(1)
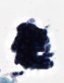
Cervical cytology, Papanicolaou stain.
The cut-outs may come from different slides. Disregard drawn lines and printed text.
Interpretation: endometrial cells.
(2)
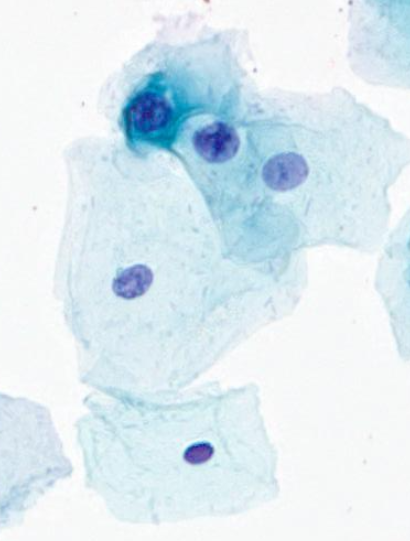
This shows intermediate squamous cell(s).
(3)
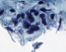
The finding here is endocervical cell(s).
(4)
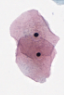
This shows superficial squamous cell(s).
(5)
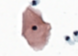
Superficial squamous cell(s).
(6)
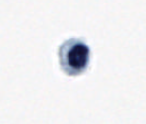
Interpretation: polymorphonuclear neutrophil(s).
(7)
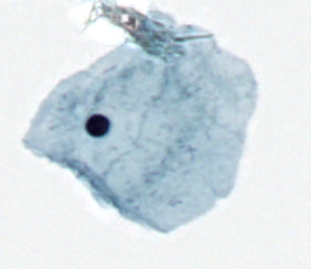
This shows superficial squamous cell(s).
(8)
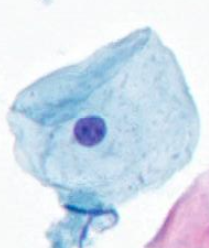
Intermediate squamous cell(s).